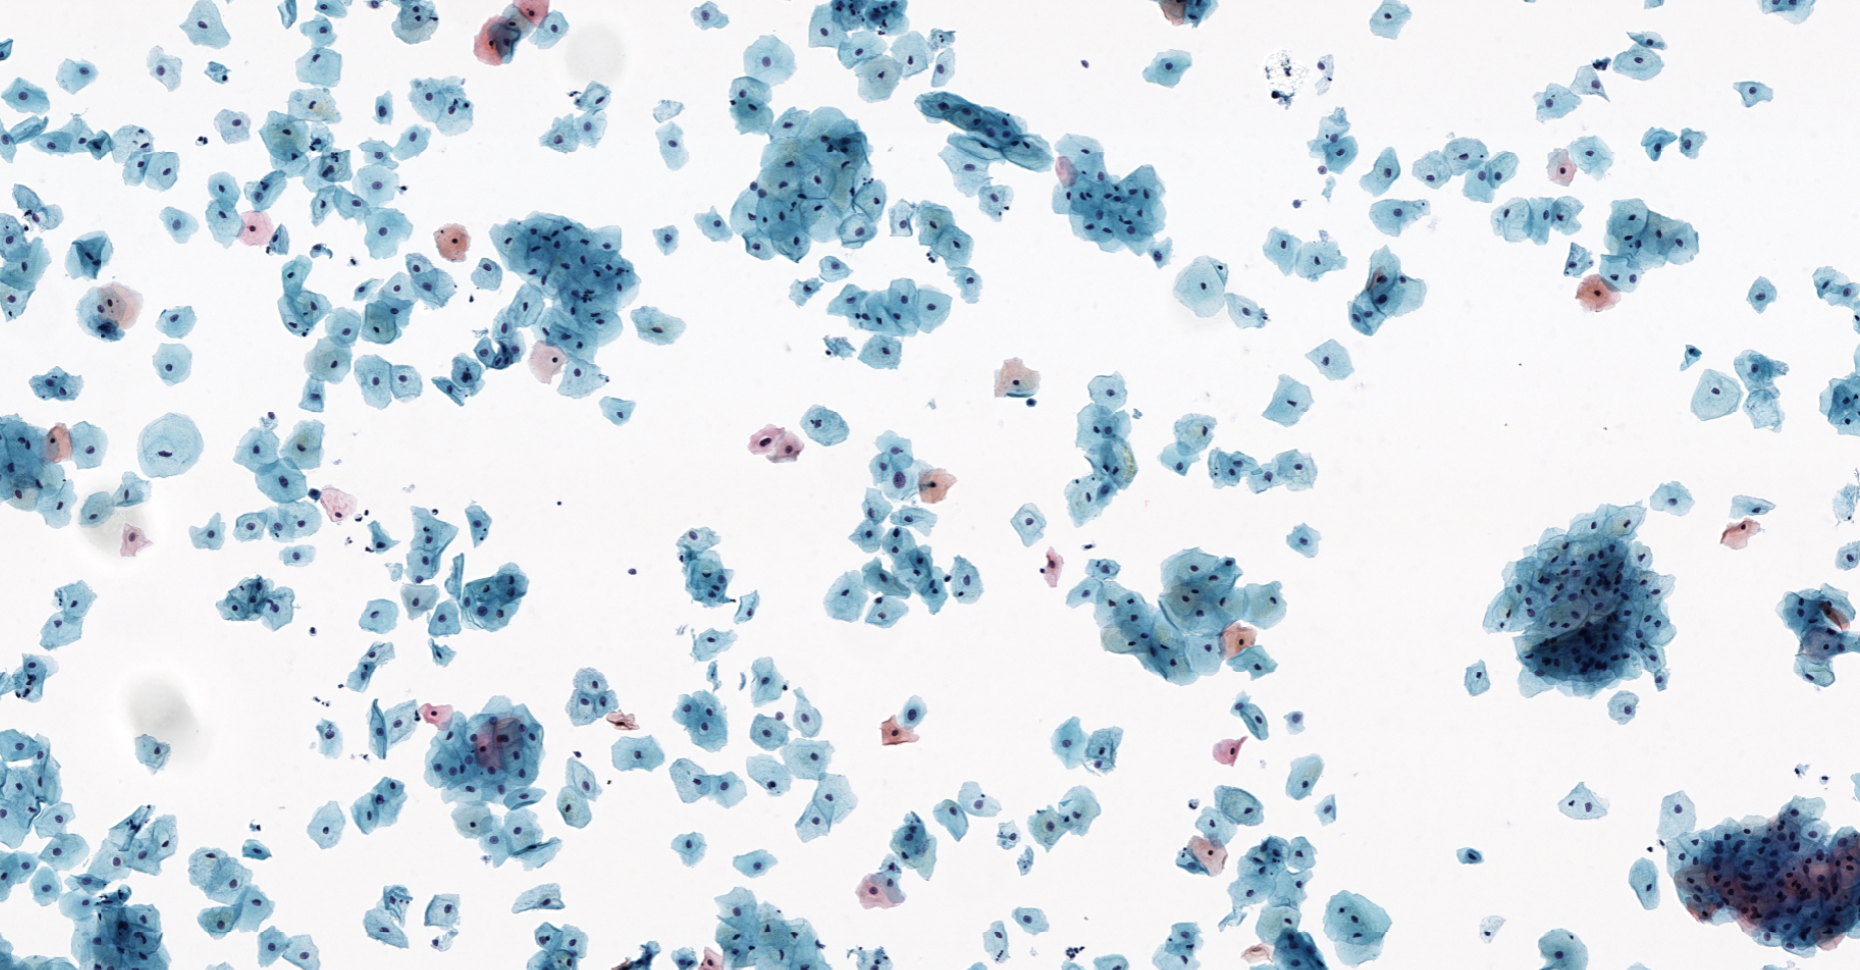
Cervical Pap test under the microscope.
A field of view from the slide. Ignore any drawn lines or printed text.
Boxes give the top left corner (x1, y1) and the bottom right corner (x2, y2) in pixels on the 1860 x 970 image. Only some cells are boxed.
ASC-US at x1=732, y1=413, x2=799, y2=467
ASC-US at x1=837, y1=434, x2=942, y2=523